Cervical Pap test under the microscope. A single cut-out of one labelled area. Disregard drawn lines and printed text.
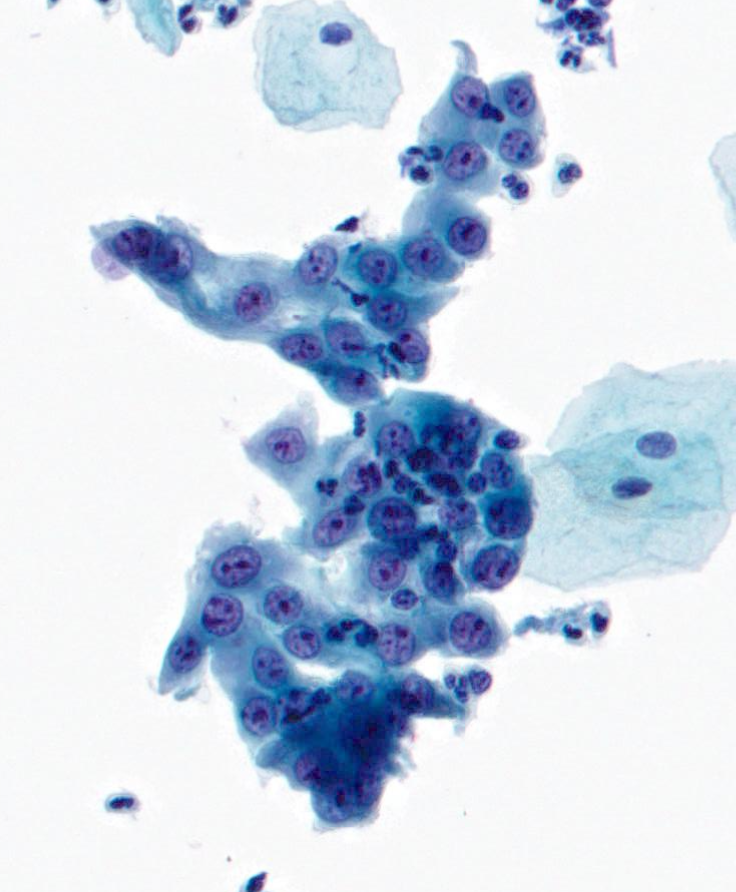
Seen here: endocervical cells with repair (category: non-neoplastic finding).